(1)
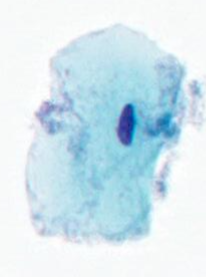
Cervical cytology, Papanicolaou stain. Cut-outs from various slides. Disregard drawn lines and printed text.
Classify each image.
Intermediate squamous cell(s).
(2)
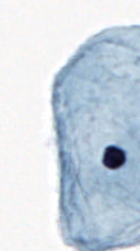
This shows superficial squamous cell(s).
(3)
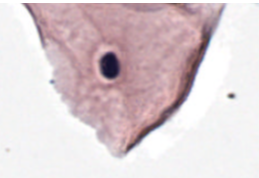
Superficial squamous cell(s).
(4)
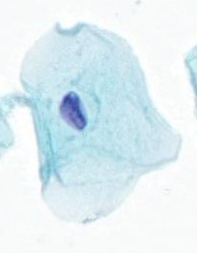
Intermediate squamous cell(s).
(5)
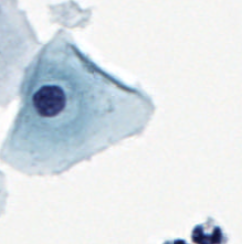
Intermediate squamous cell(s). Category: normal cellular component.
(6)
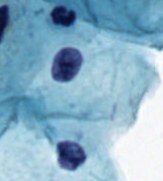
Intermediate squamous cell(s).